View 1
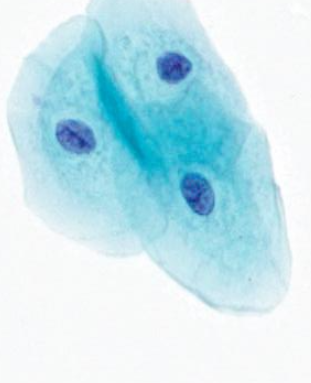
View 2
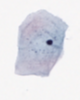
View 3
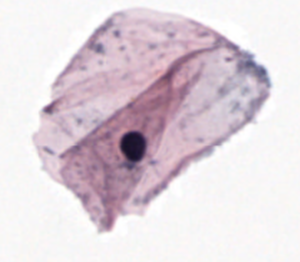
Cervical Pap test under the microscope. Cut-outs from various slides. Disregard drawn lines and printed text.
View 1: intermediate squamous cell(s)
View 2: superficial squamous cell(s)
View 3: superficial squamous cell(s)